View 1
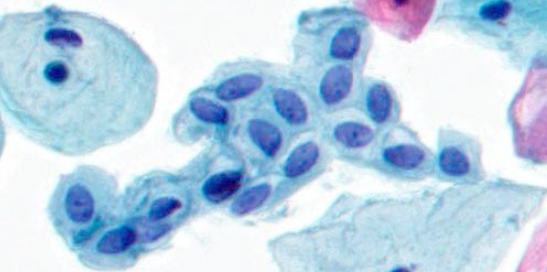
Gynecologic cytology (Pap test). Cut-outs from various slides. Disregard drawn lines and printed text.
Squamous metaplasia.
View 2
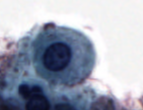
The finding here is basal cell(s).
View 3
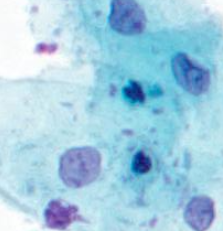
Interpretation: Gardnerella vaginalis (shift in flora suggestive of bacterial vaginosis).
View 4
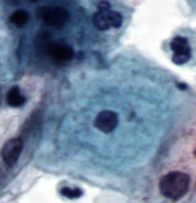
This shows superficial squamous cell(s).